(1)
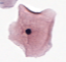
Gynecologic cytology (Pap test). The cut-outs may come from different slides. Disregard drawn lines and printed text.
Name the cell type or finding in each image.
Interpretation: superficial squamous cell(s).
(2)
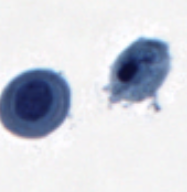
Parabasal cell(s).
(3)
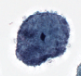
Gardnerella vaginalis. Category: organism.
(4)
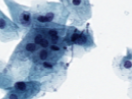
This shows Candida spp.
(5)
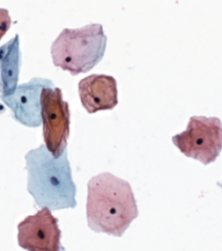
Superficial squamous cell(s). Category: normal cellular component.
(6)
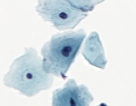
Intermediate squamous cell(s). Category: normal cellular component.
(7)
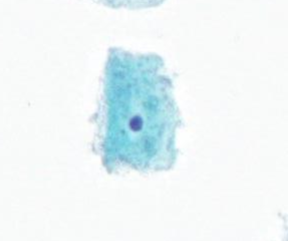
This shows superficial squamous cell(s).
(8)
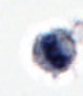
Read as polymorphonuclear neutrophil(s).